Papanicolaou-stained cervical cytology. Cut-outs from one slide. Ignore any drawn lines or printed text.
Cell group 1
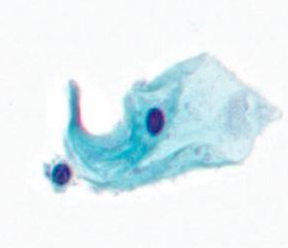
{"finding": "intermediate squamous cell(s)", "category": "normal cellular component"}
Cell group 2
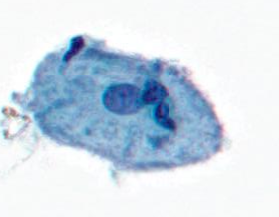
{"finding": "Gardnerella vaginalis", "category": "organism"}
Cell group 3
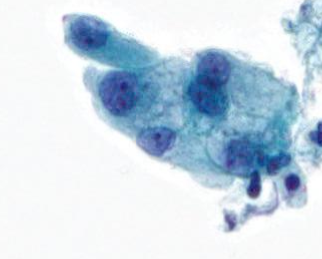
{"finding": "endocervical cell(s)", "category": "normal cellular component"}
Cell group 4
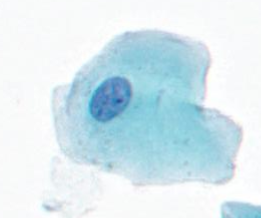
{"finding": "squamous metaplasia", "category": "non-neoplastic finding"}